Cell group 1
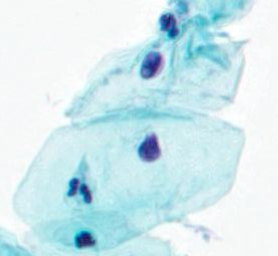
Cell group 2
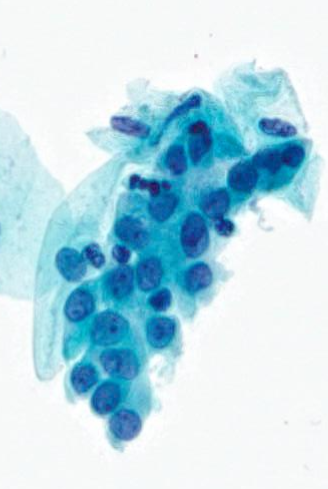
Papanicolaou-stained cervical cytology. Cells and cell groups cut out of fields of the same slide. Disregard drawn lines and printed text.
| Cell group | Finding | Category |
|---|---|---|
| 1 | superficial squamous cell(s) | normal cellular component |
| 2 | endocervical cell(s) | normal cellular component |